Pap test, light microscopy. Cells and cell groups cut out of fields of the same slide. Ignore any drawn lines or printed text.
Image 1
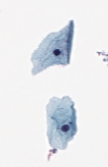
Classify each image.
Interpretation: intermediate squamous cell(s).
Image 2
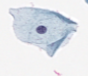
Intermediate squamous cell(s).
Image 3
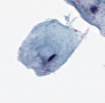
The finding here is intermediate squamous cell(s).
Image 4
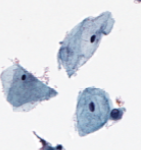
Read as intermediate squamous cell(s).
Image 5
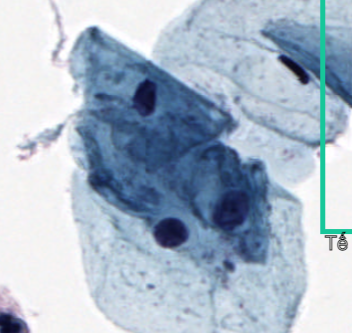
This shows intermediate squamous cell(s).
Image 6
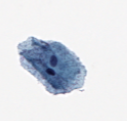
Interpretation: intermediate squamous cell(s).